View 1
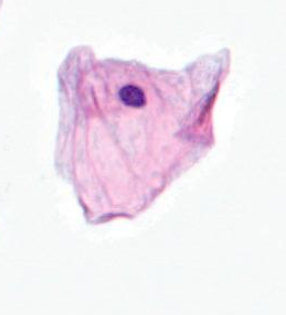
Papanicolaou-stained cervical cytology.
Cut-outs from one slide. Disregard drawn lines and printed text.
The finding here is superficial squamous cell(s).
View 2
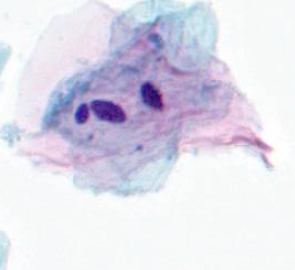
The finding here is atypical squamous cells of undetermined significance (ASC-US).
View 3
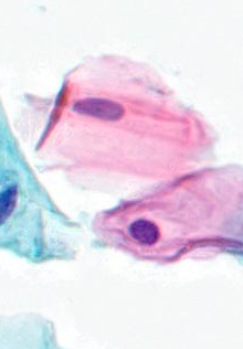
This shows atypical squamous cells of undetermined significance (ASC-US).
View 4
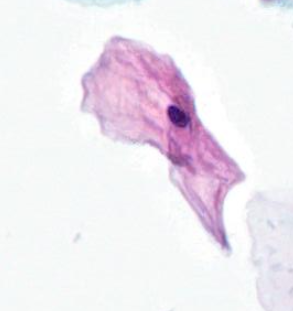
Interpretation: superficial squamous cell(s).
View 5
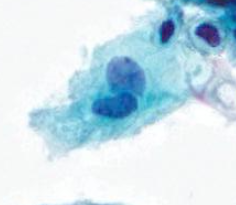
LSIL.
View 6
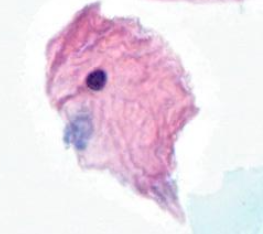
Superficial squamous cell(s). Category: normal cellular component.